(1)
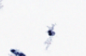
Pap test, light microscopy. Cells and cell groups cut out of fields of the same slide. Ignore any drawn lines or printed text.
This shows neutrophil(s).
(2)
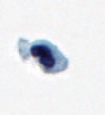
Read as neutrophil(s).
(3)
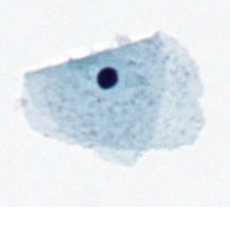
This shows intermediate squamous cell(s).